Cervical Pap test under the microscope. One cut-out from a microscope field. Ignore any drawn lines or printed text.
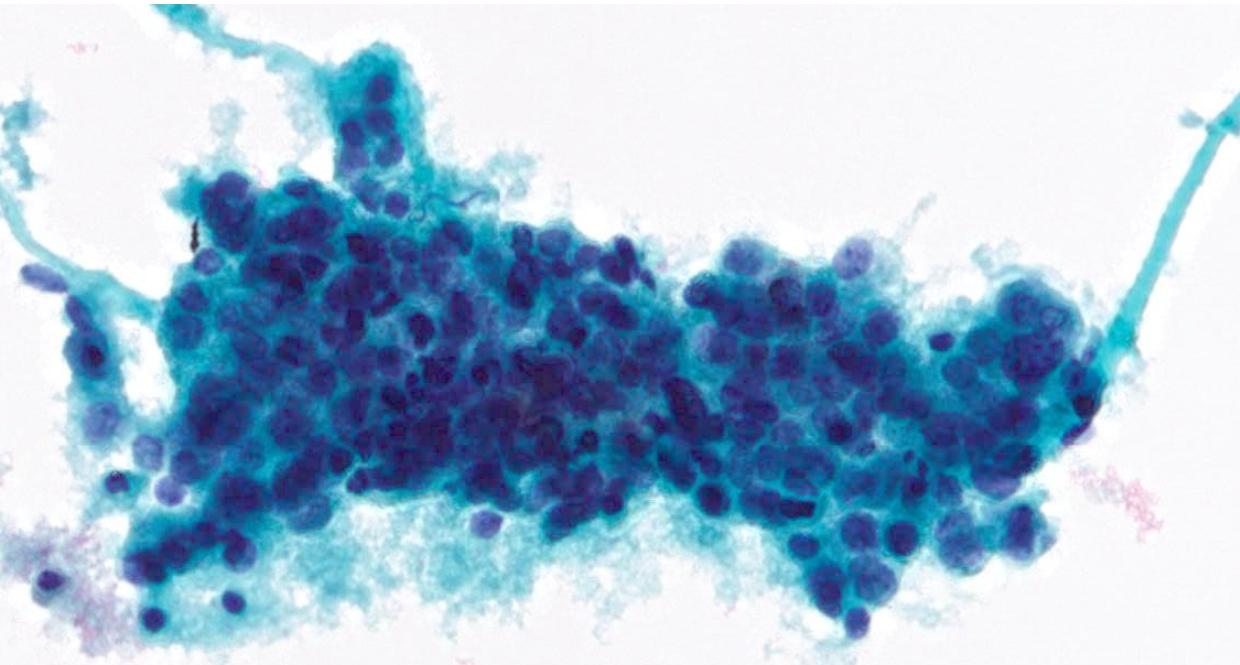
{"finding": "endocervical cell(s)", "category": "normal cellular component"}